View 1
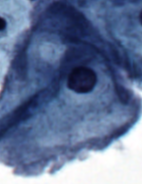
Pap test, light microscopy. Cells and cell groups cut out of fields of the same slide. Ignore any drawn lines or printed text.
Seen here: intermediate squamous cell(s) (category: normal cellular component).
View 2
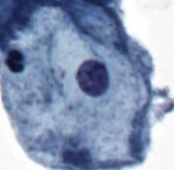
The finding here is intermediate squamous cell(s).
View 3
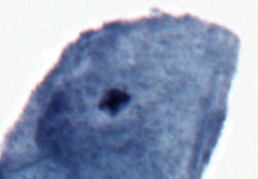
Read as shift in flora suggestive of bacterial vaginosis.
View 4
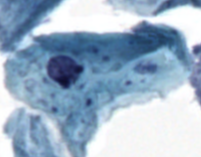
Intermediate squamous cell(s).
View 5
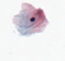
The finding here is superficial squamous cell(s).